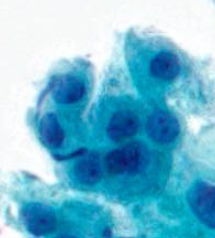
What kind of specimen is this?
Cervical cytology, Papanicolaou stain.
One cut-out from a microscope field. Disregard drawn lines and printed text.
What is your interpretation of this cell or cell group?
Squamous metaplasia. Category: non-neoplastic finding.